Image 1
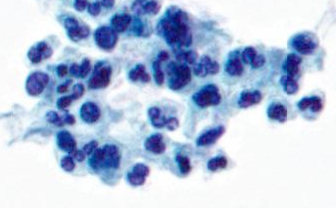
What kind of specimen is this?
Cervical Pap test under the microscope.
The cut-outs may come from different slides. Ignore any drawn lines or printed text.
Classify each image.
This shows polymorphonuclear neutrophil(s).
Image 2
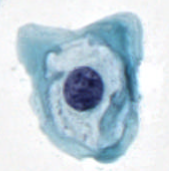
Low-grade squamous intraepithelial lesion (LSIL). Category: epithelial cell abnormality, squamous.
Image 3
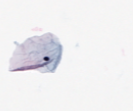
Interpretation: superficial squamous cell(s).
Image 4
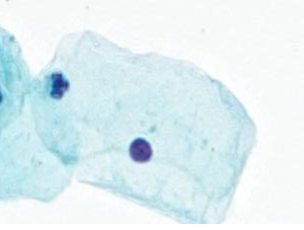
Read as superficial squamous cell(s).
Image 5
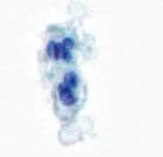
Polymorphonuclear neutrophil(s).